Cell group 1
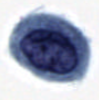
Gynecologic cytology (Pap test).
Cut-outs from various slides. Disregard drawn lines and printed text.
The finding here is ASC-H.
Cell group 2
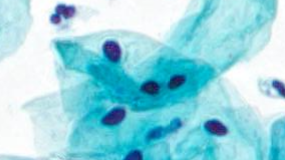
This shows atypical squamous cells of undetermined significance (ASC-US).
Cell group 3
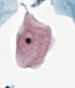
Read as superficial squamous cell(s).
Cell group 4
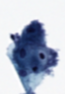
Gardnerella vaginalis. Category: organism.